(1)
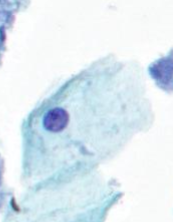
Papanicolaou-stained cervical cytology.
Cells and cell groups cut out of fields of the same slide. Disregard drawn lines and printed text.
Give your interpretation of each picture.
Intermediate squamous cell(s). Category: normal cellular component.
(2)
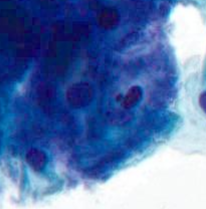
Read as Gardnerella vaginalis (shift in flora suggestive of bacterial vaginosis).
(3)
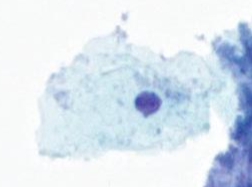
The finding here is intermediate squamous cell(s).